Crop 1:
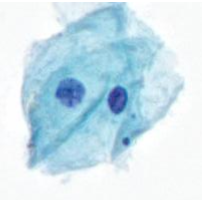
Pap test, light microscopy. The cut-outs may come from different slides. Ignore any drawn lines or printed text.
Interpretation: ASC-US.
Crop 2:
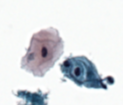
Seen here: superficial squamous cell(s) (category: normal cellular component).
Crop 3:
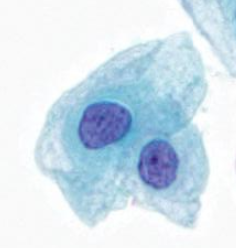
Interpretation: LSIL.
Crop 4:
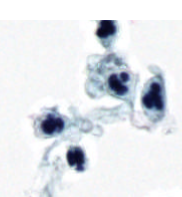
Read as neutrophil(s).
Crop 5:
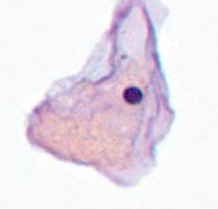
This shows superficial squamous cell(s).